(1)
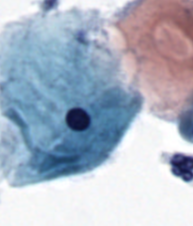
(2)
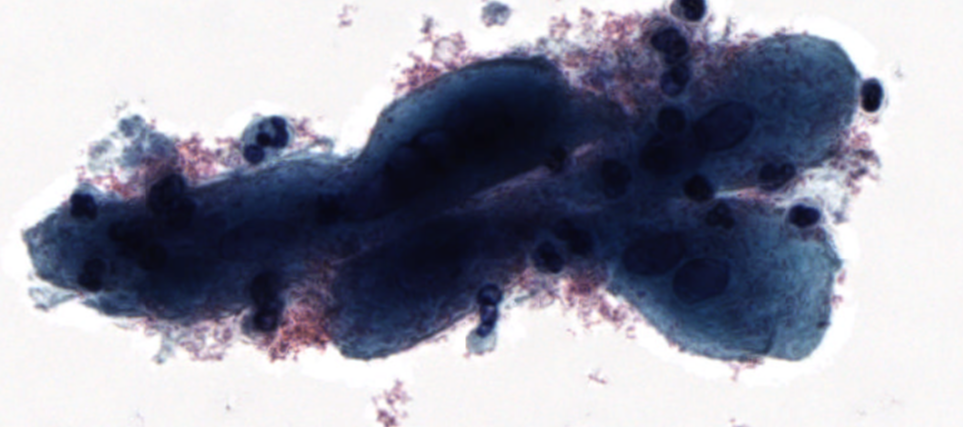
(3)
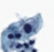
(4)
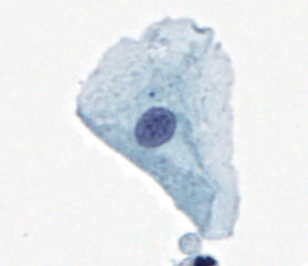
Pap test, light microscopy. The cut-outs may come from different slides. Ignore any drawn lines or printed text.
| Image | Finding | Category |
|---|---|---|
| 1 | superficial squamous cell(s) | normal cellular component |
| 2 | HSV-infected cell(s) | organism |
| 3 | low-grade squamous intraepithelial lesion (LSIL) | epithelial cell abnormality, squamous |
| 4 | intermediate squamous cell(s) | normal cellular component |